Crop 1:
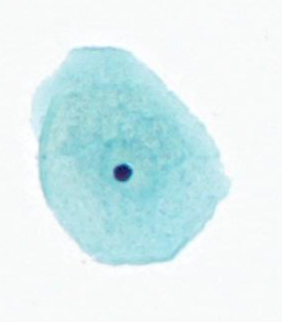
Pap test, light microscopy.
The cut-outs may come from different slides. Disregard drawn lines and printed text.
{"finding": "superficial squamous cell(s)", "category": "normal cellular component"}
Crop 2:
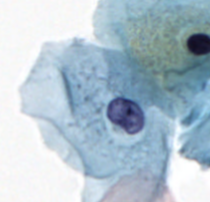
{"finding": "intermediate squamous cell(s)", "category": "normal cellular component"}
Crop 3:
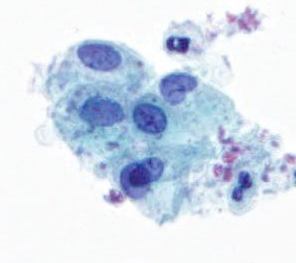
{"finding": "ASC-US", "category": "epithelial cell abnormality, squamous"}
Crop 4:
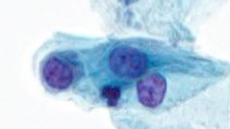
{"finding": "intermediate squamous cell(s)", "category": "normal cellular component"}
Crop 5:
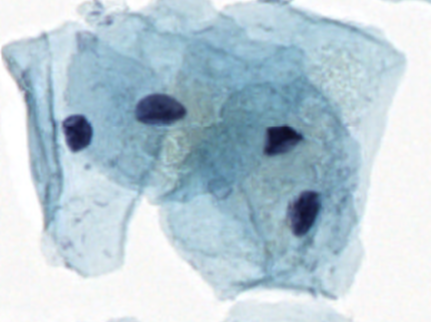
{"finding": "intermediate squamous cell(s)", "category": "normal cellular component"}
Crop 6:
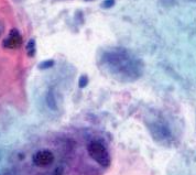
{"finding": "Trichomonas vaginalis", "category": "organism"}